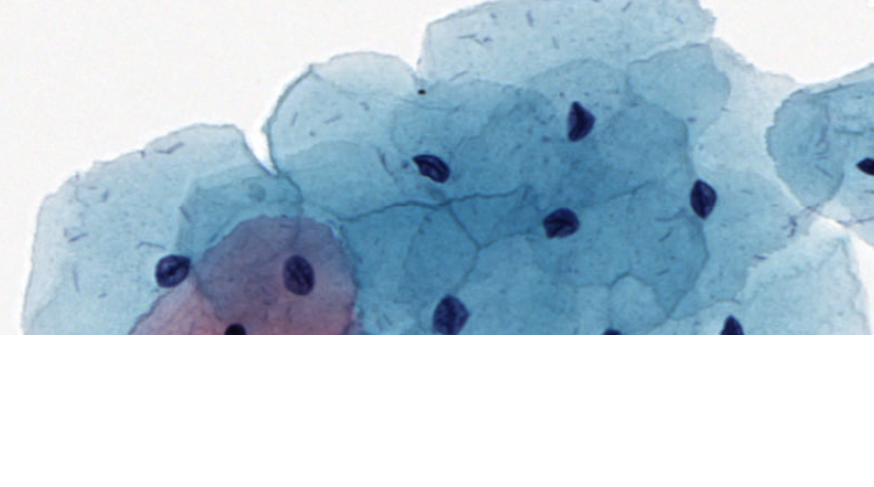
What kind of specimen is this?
Pap test, light microscopy.
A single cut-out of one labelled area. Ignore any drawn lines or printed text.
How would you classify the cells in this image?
Interpretation: intermediate squamous cell(s).